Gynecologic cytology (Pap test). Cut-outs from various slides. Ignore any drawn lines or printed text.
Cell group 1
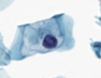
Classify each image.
Low-grade squamous intraepithelial lesion (LSIL). Category: epithelial cell abnormality, squamous.
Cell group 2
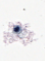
Read as neutrophil(s).
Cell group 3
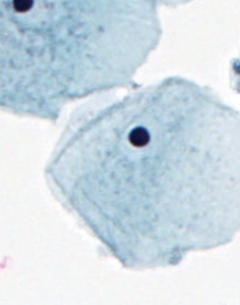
Interpretation: superficial squamous cell(s).
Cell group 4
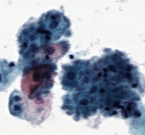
This shows squamous cell(s) with repair.
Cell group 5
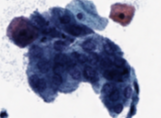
Low-grade squamous intraepithelial lesion (LSIL). Category: epithelial cell abnormality, squamous.
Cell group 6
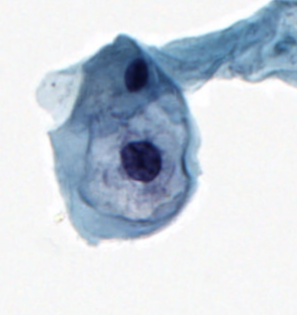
This shows low-grade squamous intraepithelial lesion (LSIL).